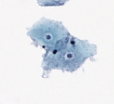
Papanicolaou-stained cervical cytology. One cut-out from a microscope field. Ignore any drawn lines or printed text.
Interpretation: squamous cell(s) with a perinuclear halo.